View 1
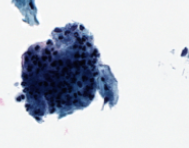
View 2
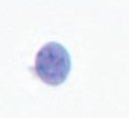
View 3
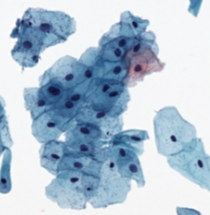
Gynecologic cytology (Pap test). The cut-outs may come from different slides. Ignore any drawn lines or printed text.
{"view_1": "neutrophil(s)", "view_2": "lymphocyte(s)", "view_3": "intermediate squamous cell(s)"}